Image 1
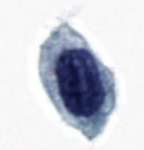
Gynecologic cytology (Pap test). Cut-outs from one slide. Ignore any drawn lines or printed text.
Interpretation: HSIL.
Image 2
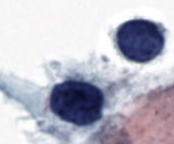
Interpretation: HSIL.
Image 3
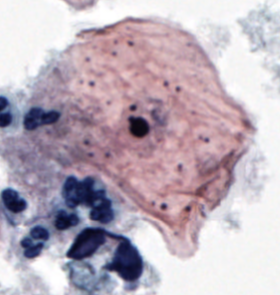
Superficial squamous cell(s). Category: normal cellular component.